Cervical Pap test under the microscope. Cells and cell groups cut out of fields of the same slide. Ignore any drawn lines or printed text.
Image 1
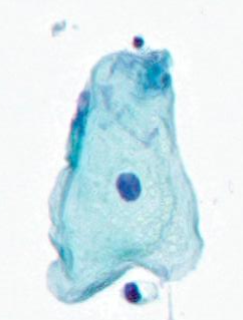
{"finding": "intermediate squamous cell(s)", "category": "normal cellular component"}
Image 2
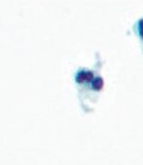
{"finding": "neutrophil(s)"}
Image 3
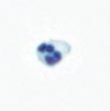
{"finding": "neutrophil(s)"}
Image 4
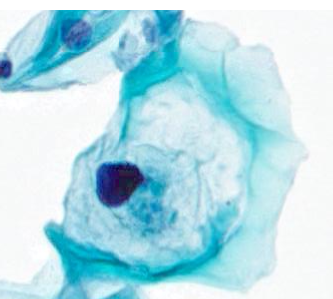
{"finding": "LSIL", "category": "epithelial cell abnormality, squamous"}
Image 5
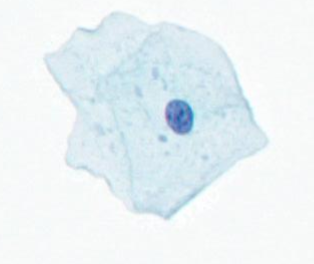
{"finding": "intermediate squamous cell(s)", "category": "normal cellular component"}
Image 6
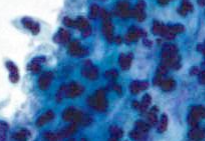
{"finding": "neutrophil(s)"}
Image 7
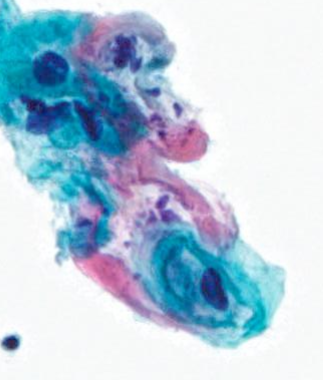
{"finding": "LSIL", "category": "epithelial cell abnormality, squamous"}
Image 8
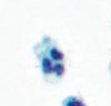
{"finding": "neutrophil(s)"}